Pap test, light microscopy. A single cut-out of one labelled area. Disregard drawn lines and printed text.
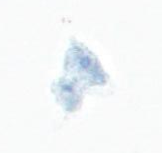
Trichomonas vaginalis.